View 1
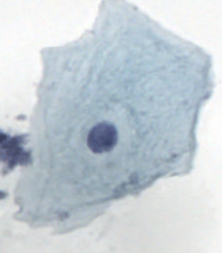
Gynecologic cytology (Pap test).
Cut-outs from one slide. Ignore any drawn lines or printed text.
Finding: intermediate squamous cell(s)
Category: normal cellular component
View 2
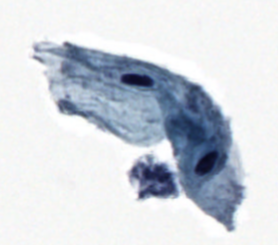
Finding: intermediate squamous cell(s)
Category: normal cellular component
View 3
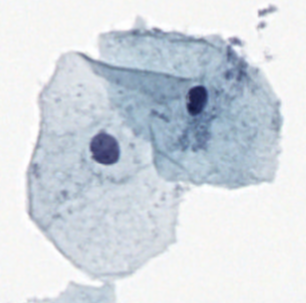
Finding: intermediate squamous cell(s)
Category: normal cellular component
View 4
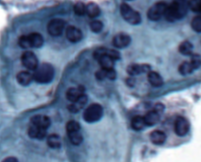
Finding: histiocyte(s)
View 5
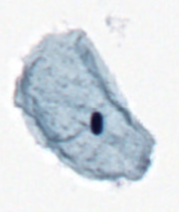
Finding: intermediate squamous cell(s)
Category: normal cellular component
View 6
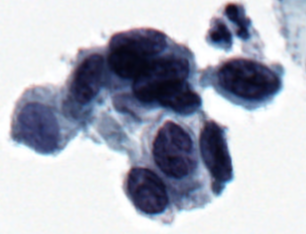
Finding: high-grade squamous intraepithelial lesion (HSIL)
Category: epithelial cell abnormality, squamous
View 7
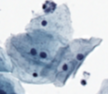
Finding: superficial squamous cell(s)
Category: normal cellular component
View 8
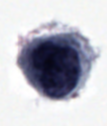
Finding: high-grade squamous intraepithelial lesion (HSIL)
Category: epithelial cell abnormality, squamous